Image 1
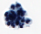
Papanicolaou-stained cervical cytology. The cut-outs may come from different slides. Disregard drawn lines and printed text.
The finding here is neutrophil(s).
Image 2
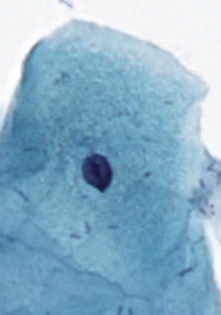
Intermediate squamous cell(s).